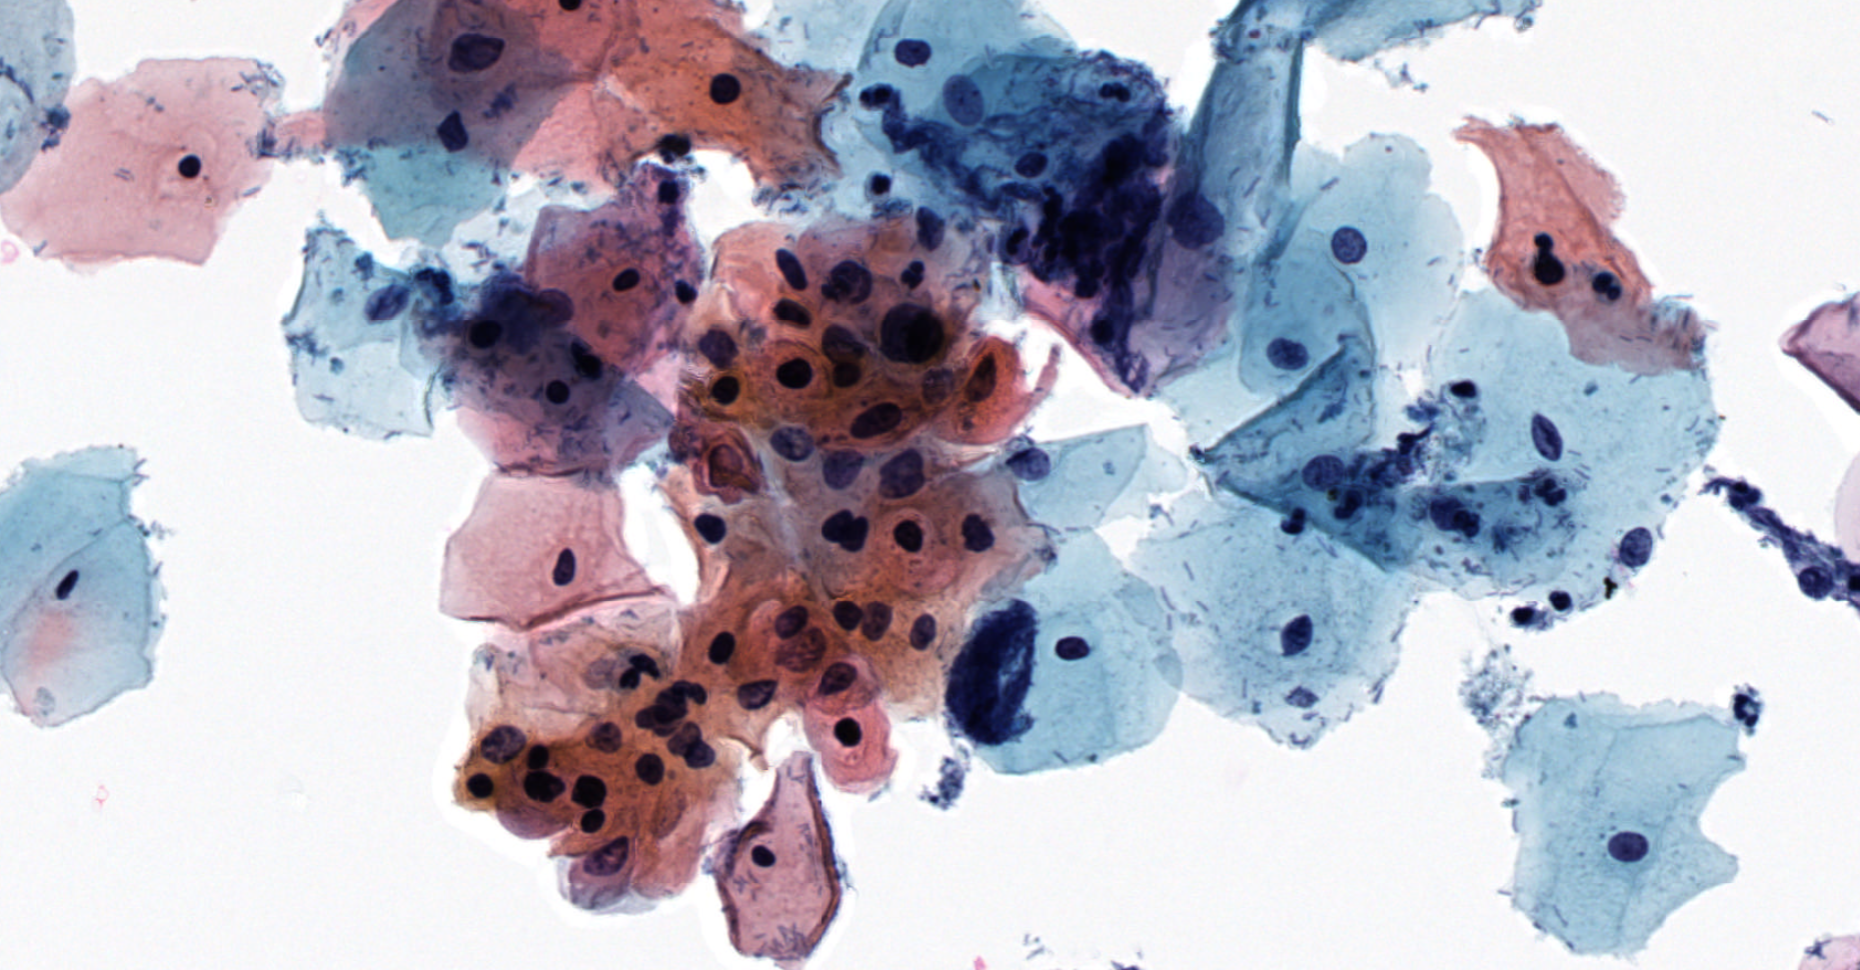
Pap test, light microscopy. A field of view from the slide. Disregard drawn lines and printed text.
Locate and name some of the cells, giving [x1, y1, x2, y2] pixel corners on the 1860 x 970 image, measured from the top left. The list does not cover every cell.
1. LSIL: [330, 128, 1198, 963]